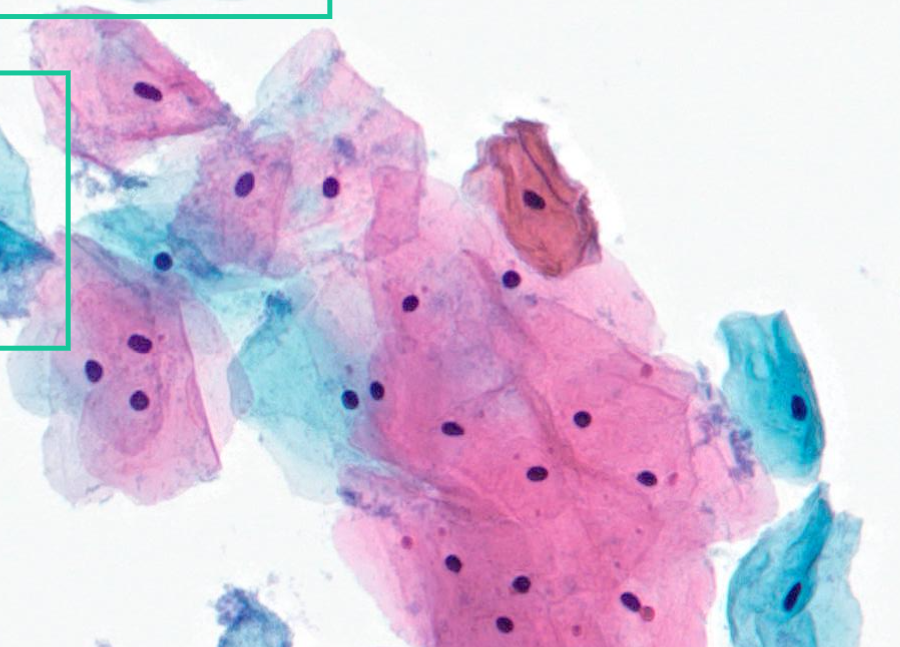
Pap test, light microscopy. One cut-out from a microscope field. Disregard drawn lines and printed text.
Seen here: superficial squamous cell(s) (category: normal cellular component).